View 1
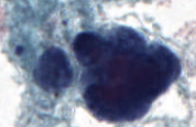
Papanicolaou-stained cervical cytology.
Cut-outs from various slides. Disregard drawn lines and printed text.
{"finding": "atypical glandular cells, NOS", "category": "epithelial cell abnormality, glandular"}
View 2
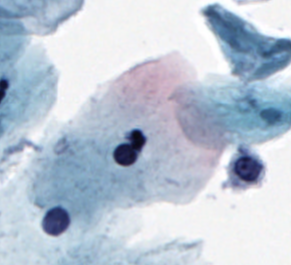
{"finding": "superficial squamous cell(s)", "category": "normal cellular component"}
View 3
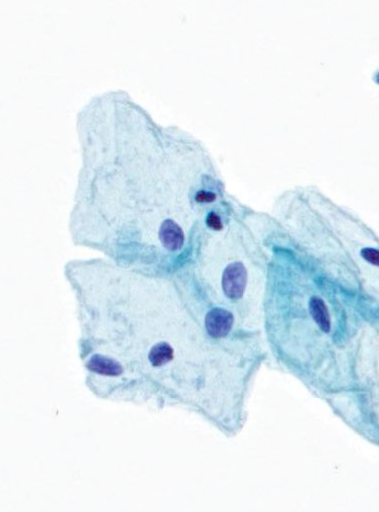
{"finding": "intermediate squamous cell(s)", "category": "normal cellular component"}